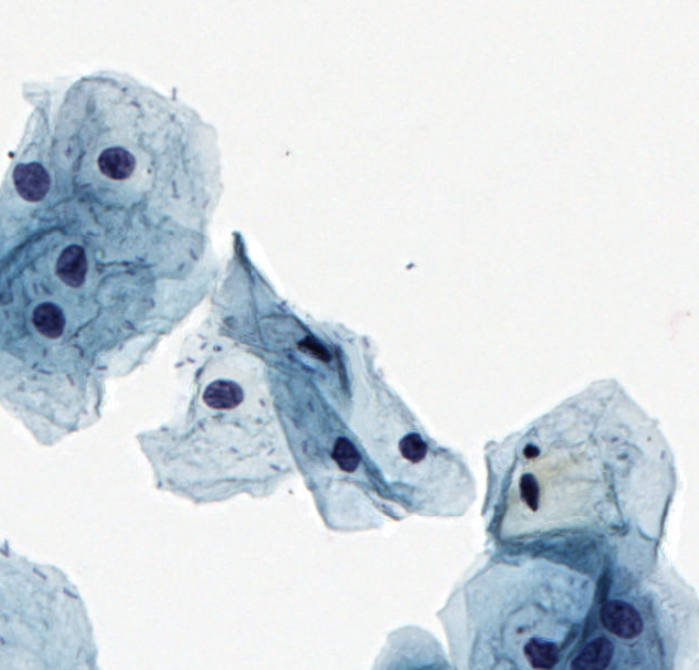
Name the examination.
Cervical cytology, Papanicolaou stain.
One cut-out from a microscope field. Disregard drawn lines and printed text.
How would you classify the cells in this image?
This shows intermediate squamous cell(s).